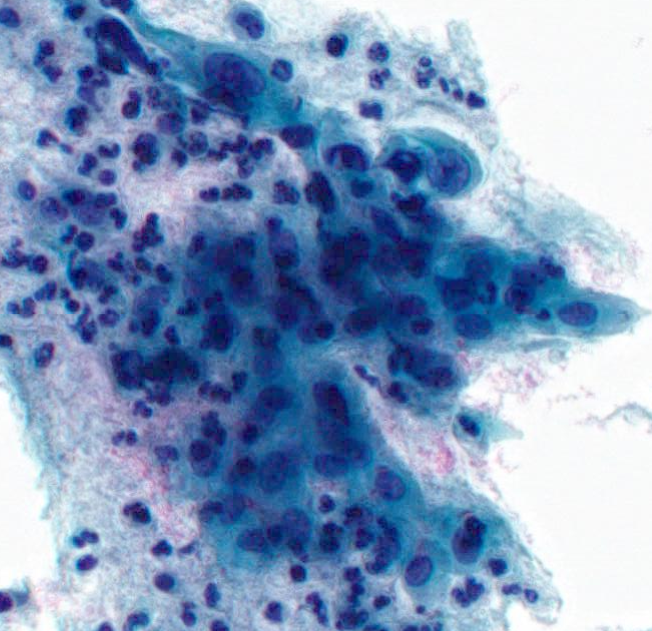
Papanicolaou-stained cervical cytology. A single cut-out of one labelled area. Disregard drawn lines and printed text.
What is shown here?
Read as HSIL.